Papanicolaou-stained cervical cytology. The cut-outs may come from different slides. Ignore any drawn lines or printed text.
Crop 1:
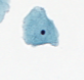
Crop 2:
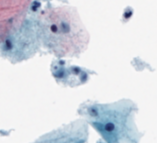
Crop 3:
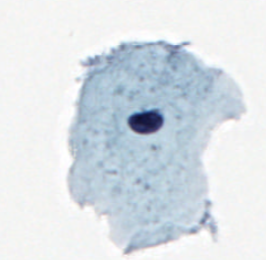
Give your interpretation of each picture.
Crop 1: superficial squamous cell(s)
Crop 2: Trichomonas vaginalis
Crop 3: intermediate squamous cell(s)